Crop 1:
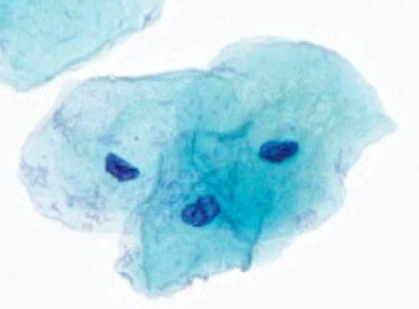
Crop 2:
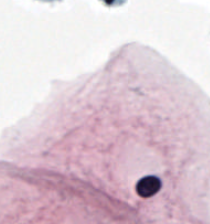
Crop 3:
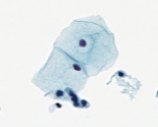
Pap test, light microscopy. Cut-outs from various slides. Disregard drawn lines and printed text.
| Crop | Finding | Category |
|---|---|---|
| 1 | intermediate squamous cell(s) | normal cellular component |
| 2 | superficial squamous cell(s) | normal cellular component |
| 3 | intermediate squamous cell(s) | normal cellular component |